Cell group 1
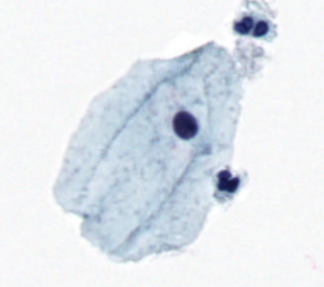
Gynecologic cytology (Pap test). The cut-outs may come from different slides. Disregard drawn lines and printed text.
Superficial squamous cell(s).
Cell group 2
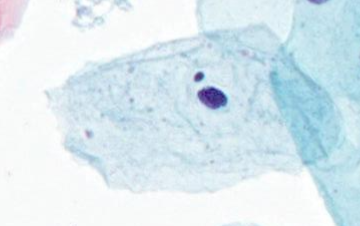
The finding here is superficial squamous cell(s).
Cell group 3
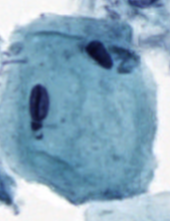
Interpretation: intermediate squamous cell(s).